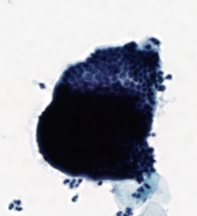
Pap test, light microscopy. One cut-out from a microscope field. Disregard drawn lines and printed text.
This shows endometrial cells.